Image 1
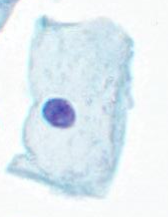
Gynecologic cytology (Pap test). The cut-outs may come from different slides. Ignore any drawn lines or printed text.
Seen here: intermediate squamous cell(s) (category: normal cellular component).
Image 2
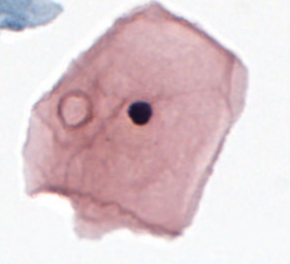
Seen here: superficial squamous cell(s) (category: normal cellular component).
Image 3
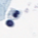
This shows neutrophil(s).
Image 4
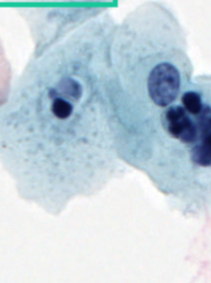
The finding here is intermediate squamous cell(s).
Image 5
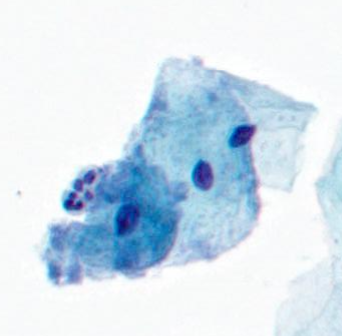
Interpretation: Gardnerella vaginalis (shift in flora suggestive of bacterial vaginosis).